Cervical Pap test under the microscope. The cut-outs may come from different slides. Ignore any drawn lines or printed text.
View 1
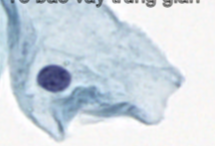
Seen here: intermediate squamous cell(s) (category: normal cellular component).
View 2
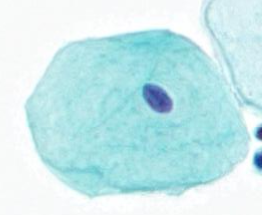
Intermediate squamous cell(s). Category: normal cellular component.
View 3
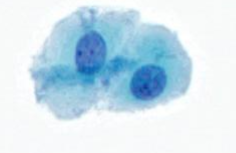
This shows squamous metaplasia.
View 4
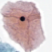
This shows superficial squamous cell(s).
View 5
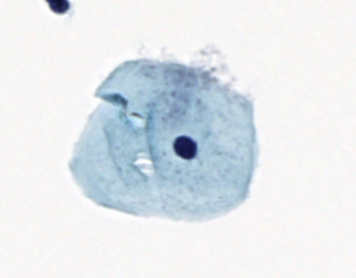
Superficial squamous cell(s).